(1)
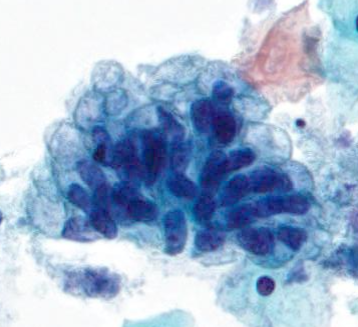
Pap test, light microscopy.
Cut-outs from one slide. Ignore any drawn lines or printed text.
Interpretation: endocervical cell(s).
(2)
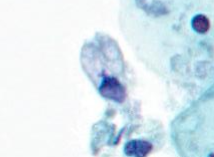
Read as endocervical cell(s).
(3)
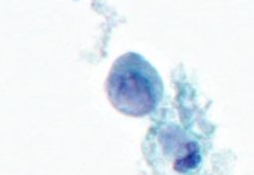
Interpretation: HSV-infected cell(s).
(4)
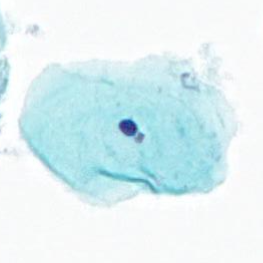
Read as superficial squamous cell(s).
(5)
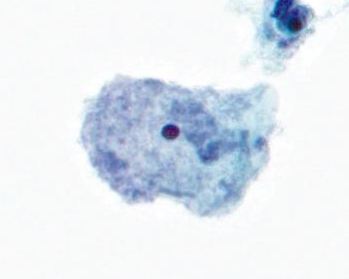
Interpretation: Gardnerella vaginalis.